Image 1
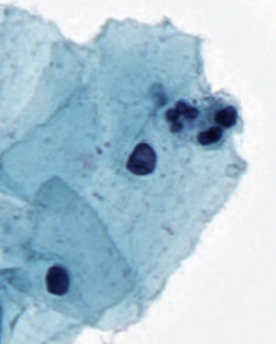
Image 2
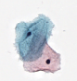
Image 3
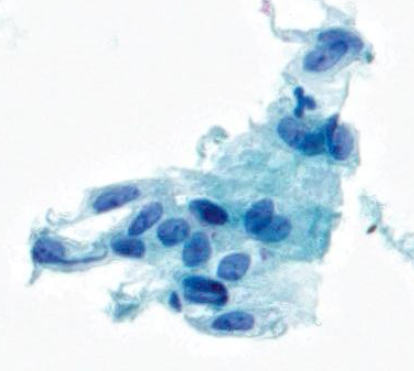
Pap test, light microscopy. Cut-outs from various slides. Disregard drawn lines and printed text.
Image 1: intermediate squamous cell(s)
Image 2: superficial squamous cell(s)
Image 3: squamous metaplasia